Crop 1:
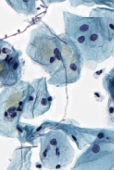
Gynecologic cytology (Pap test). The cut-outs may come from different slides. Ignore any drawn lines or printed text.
The finding here is Candida spp.
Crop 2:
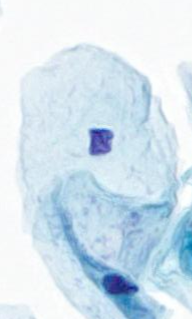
Interpretation: ASC-US.
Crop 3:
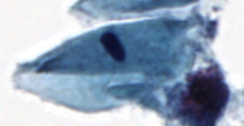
Superficial squamous cell(s).
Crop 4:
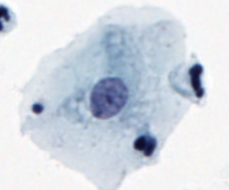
Seen here: intermediate squamous cell(s) (category: normal cellular component).